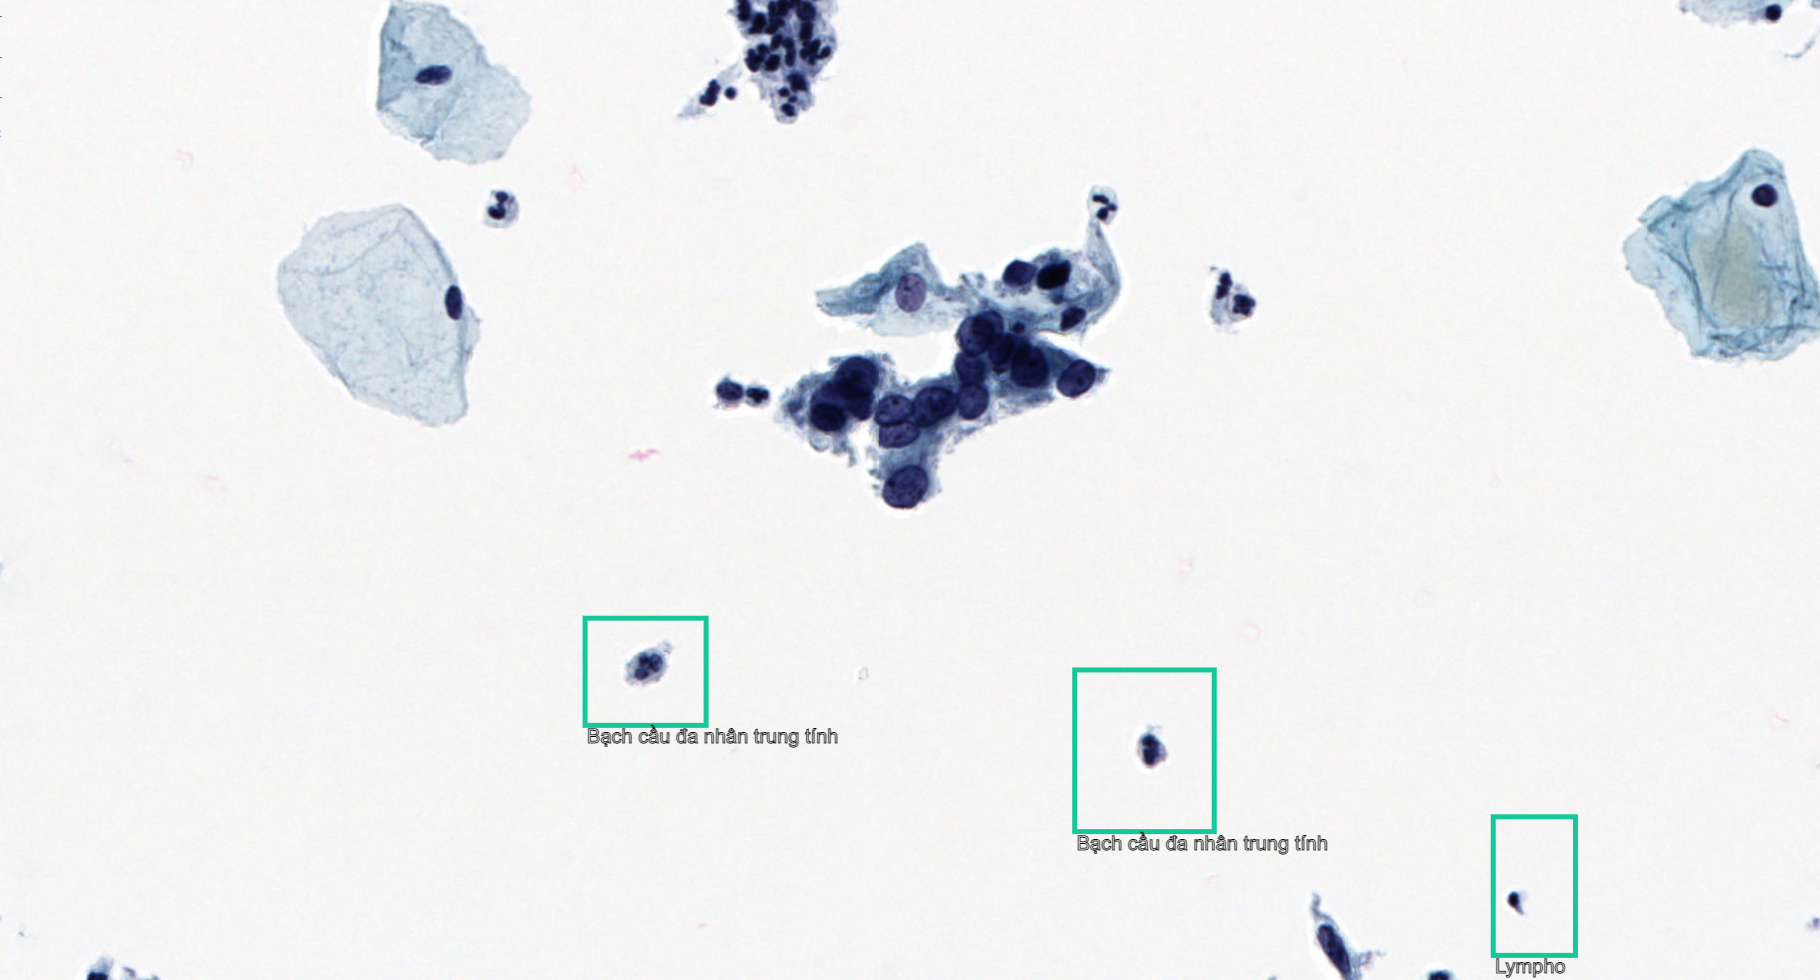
Gynecologic cytology (Pap test).
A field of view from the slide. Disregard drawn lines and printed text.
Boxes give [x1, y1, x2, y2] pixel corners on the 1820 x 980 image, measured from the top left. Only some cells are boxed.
1. Intermediate squamous cell(s): [255, 205, 507, 453]
2. Intermediate squamous cell(s): [326, 2, 562, 172]
3. Atypical squamous cells, cannot exclude HSIL (ASC-H): [869, 302, 1153, 590]
4. Superficial squamous cell(s): [1579, 93, 1820, 446]